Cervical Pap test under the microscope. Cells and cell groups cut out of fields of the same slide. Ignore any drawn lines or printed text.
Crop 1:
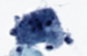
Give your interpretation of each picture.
Seen here: Gardnerella vaginalis (shift in flora suggestive of bacterial vaginosis) (category: organism).
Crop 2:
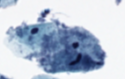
Gardnerella vaginalis (shift in flora suggestive of bacterial vaginosis). Category: organism.
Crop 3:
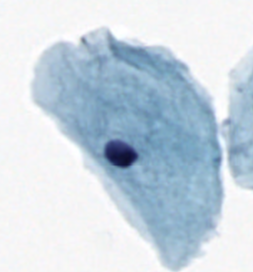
Seen here: intermediate squamous cell(s) (category: normal cellular component).
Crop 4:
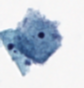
This shows Gardnerella vaginalis (shift in flora suggestive of bacterial vaginosis).
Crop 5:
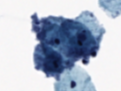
Read as Gardnerella vaginalis (shift in flora suggestive of bacterial vaginosis).
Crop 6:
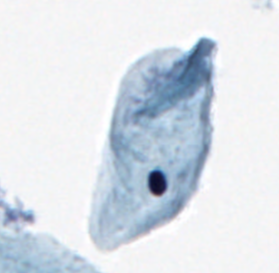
Superficial squamous cell(s). Category: normal cellular component.
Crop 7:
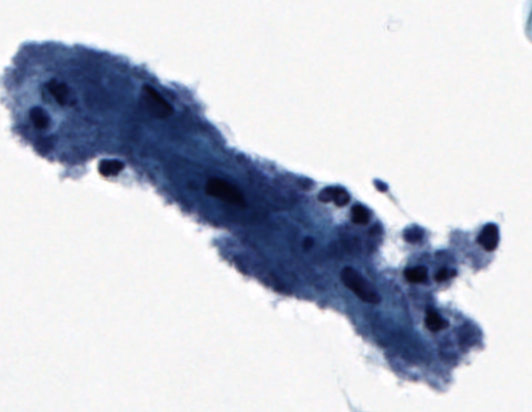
Read as Gardnerella vaginalis (shift in flora suggestive of bacterial vaginosis).
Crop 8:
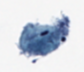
Seen here: Gardnerella vaginalis (shift in flora suggestive of bacterial vaginosis) (category: organism).